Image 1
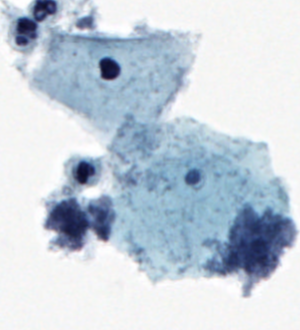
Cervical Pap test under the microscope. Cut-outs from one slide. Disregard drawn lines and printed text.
Finding: superficial squamous cell(s)
Category: normal cellular component
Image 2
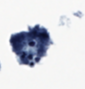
Finding: Gardnerella vaginalis (shift in flora suggestive of bacterial vaginosis)
Category: organism
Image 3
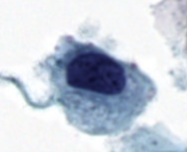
Finding: atypical squamous cells, cannot exclude HSIL (ASC-H)
Category: epithelial cell abnormality, squamous
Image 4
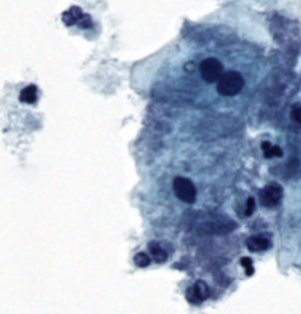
Finding: Gardnerella vaginalis (shift in flora suggestive of bacterial vaginosis)
Category: organism